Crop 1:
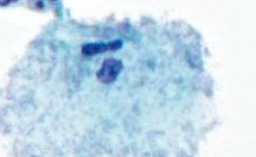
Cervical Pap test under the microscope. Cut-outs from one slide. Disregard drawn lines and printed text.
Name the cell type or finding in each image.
Read as Gardnerella vaginalis.
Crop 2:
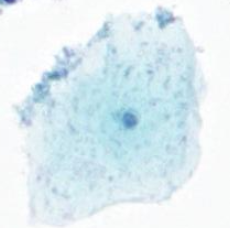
Read as Gardnerella vaginalis.
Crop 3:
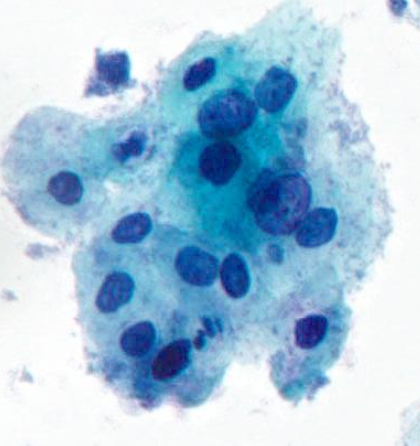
Read as LSIL.
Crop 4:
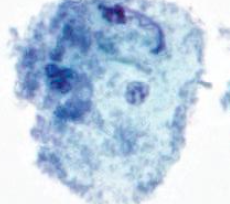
Gardnerella vaginalis.
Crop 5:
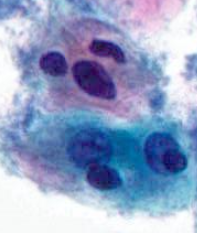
The finding here is LSIL.
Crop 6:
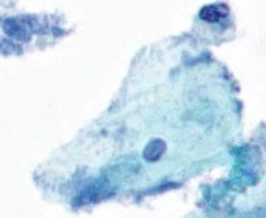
The finding here is superficial squamous cell(s).